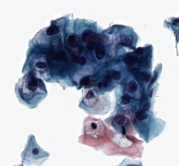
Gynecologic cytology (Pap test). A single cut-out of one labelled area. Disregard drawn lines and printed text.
Seen here: LSIL (category: epithelial cell abnormality, squamous).